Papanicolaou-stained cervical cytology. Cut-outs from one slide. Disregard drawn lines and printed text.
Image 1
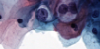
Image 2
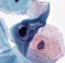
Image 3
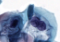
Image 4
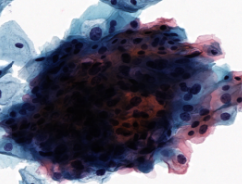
Image 1: low-grade squamous intraepithelial lesion (LSIL)
Image 2: low-grade squamous intraepithelial lesion (LSIL)
Image 3: low-grade squamous intraepithelial lesion (LSIL)
Image 4: low-grade squamous intraepithelial lesion (LSIL)